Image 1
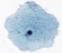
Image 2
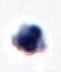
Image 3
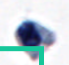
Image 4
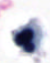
Gynecologic cytology (Pap test).
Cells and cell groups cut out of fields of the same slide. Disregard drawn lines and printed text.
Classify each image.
Image 1: superficial squamous cell(s)
Image 2: polymorphonuclear neutrophil(s)
Image 3: polymorphonuclear neutrophil(s)
Image 4: polymorphonuclear neutrophil(s)